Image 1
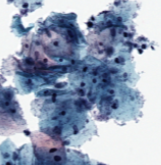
Pap test, light microscopy.
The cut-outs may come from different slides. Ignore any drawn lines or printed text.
Gardnerella vaginalis (shift in flora suggestive of bacterial vaginosis).
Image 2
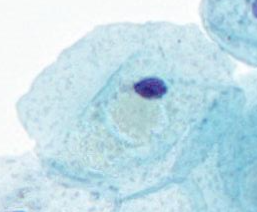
Seen here: superficial squamous cell(s) (category: normal cellular component).